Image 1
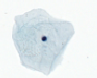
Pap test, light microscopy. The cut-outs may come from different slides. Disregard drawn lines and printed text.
Interpretation: superficial squamous cell(s).
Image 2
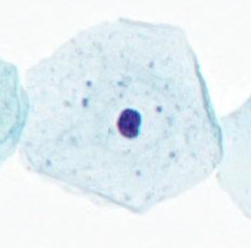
The finding here is superficial squamous cell(s).
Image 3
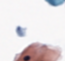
Trichomonas vaginalis. Category: organism.
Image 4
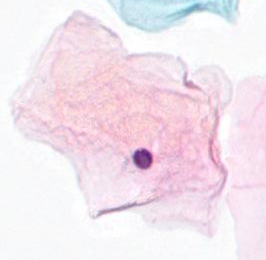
Seen here: superficial squamous cell(s) (category: normal cellular component).